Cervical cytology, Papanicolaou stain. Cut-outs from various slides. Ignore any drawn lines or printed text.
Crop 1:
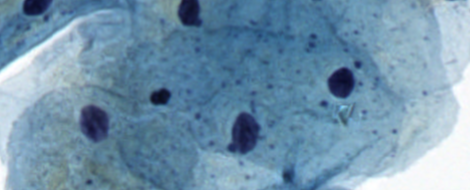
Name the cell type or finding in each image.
Seen here: intermediate squamous cell(s) (category: normal cellular component).
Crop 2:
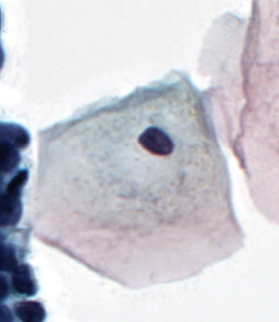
Intermediate squamous cell(s).
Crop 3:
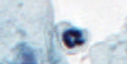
The finding here is neutrophil(s).
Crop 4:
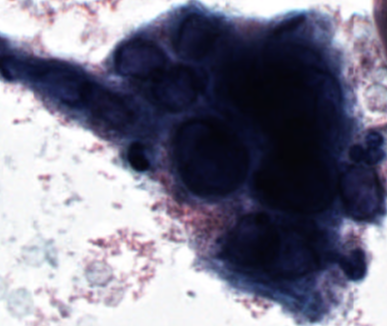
Cellular changes consistent with herpes simplex virus. Category: organism.
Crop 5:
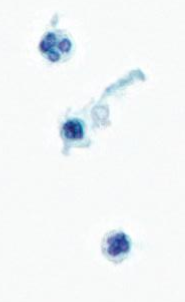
The finding here is neutrophil(s).
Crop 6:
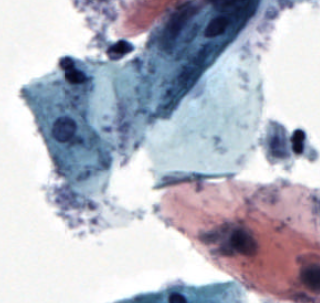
The finding here is Gardnerella vaginalis (shift in flora suggestive of bacterial vaginosis).
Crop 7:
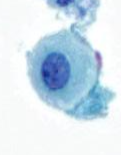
Interpretation: parabasal cell(s).
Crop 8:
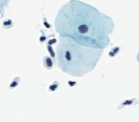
Intermediate squamous cell(s). Category: normal cellular component.